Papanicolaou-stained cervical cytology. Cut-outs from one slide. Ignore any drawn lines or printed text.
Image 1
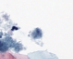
The finding here is Trichomonas vaginalis.
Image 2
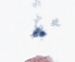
The finding here is Trichomonas vaginalis.
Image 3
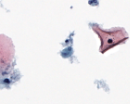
Trichomonas vaginalis. Category: organism.
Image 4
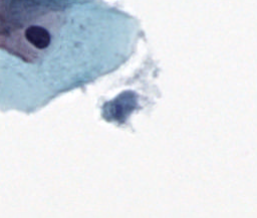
Interpretation: Trichomonas vaginalis.
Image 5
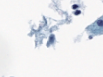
Interpretation: Trichomonas vaginalis.